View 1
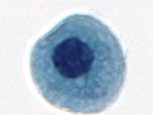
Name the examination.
Papanicolaou-stained cervical cytology.
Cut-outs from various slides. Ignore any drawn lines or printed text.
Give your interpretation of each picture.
The finding here is parabasal cell(s).
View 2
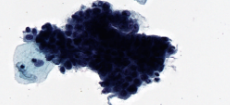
The finding here is atypical glandular cells, NOS.
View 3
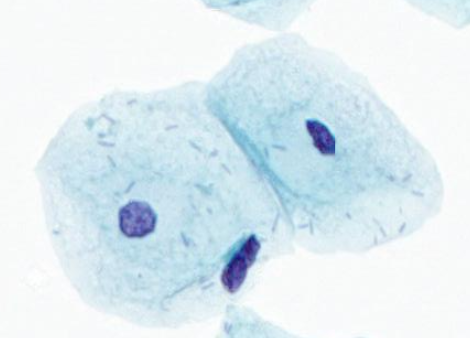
Superficial squamous cell(s). Category: normal cellular component.
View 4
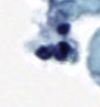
Neutrophil(s).
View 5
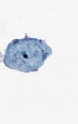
Seen here: Gardnerella vaginalis (shift in flora suggestive of bacterial vaginosis) (category: organism).
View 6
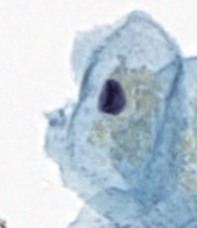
The finding here is intermediate squamous cell(s).